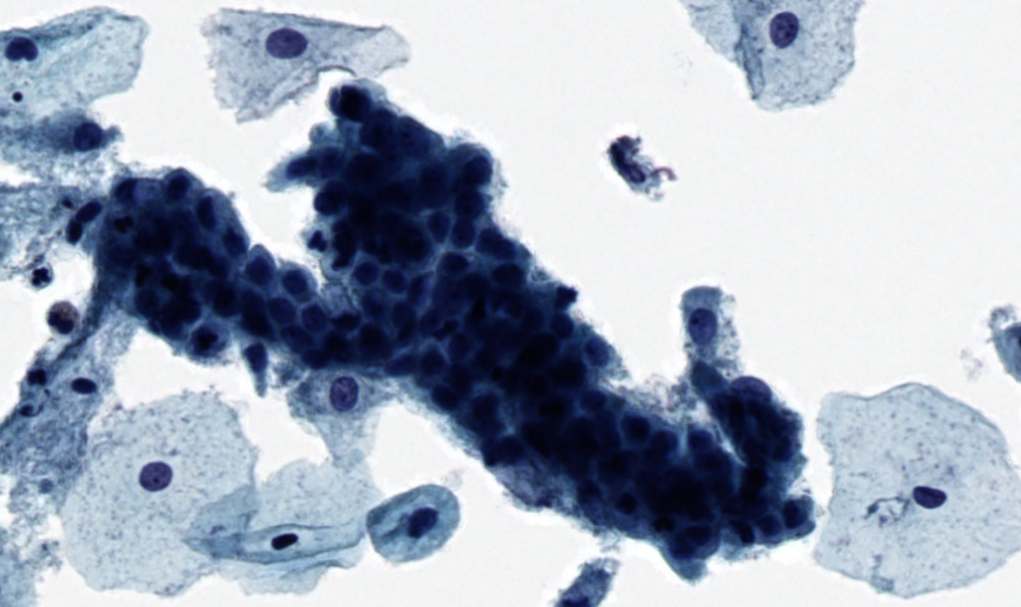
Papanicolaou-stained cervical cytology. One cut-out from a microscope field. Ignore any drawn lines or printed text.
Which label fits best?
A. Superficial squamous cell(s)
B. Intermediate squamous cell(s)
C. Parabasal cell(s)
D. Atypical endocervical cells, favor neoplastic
C. Parabasal cell(s)